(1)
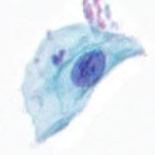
Cervical Pap test under the microscope.
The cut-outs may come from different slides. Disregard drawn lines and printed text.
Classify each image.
Read as intermediate squamous cell(s).
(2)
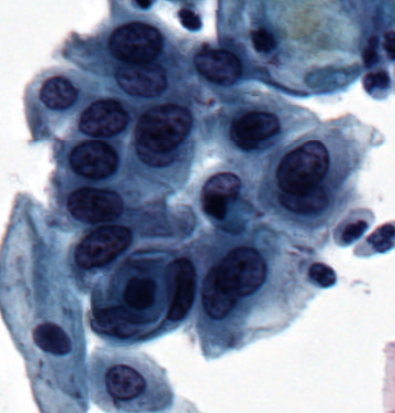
Interpretation: HSIL.
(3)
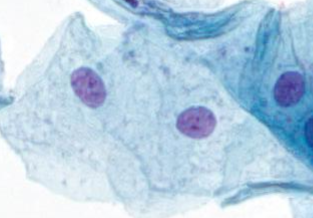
Intermediate squamous cell(s).
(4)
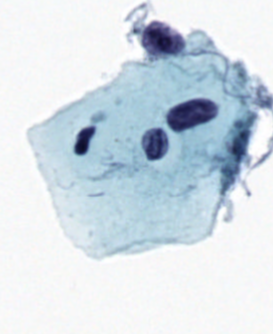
Intermediate squamous cell(s). Category: normal cellular component.